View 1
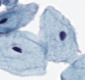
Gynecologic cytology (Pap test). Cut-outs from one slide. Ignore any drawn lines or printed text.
{"finding": "intermediate squamous cell(s)", "category": "normal cellular component"}
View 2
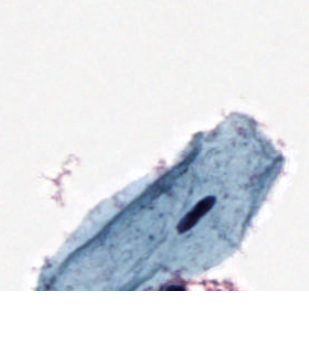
{"finding": "intermediate squamous cell(s)", "category": "normal cellular component"}
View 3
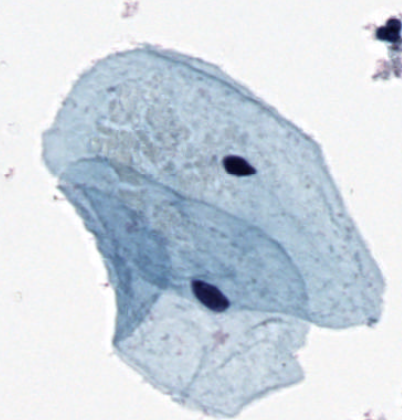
{"finding": "superficial squamous cell(s)", "category": "normal cellular component"}
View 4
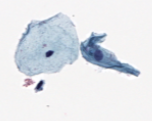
{"finding": "intermediate squamous cell(s)", "category": "normal cellular component"}